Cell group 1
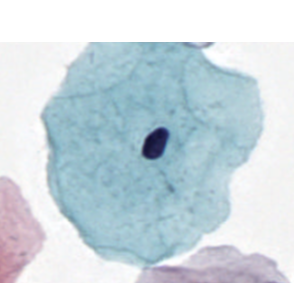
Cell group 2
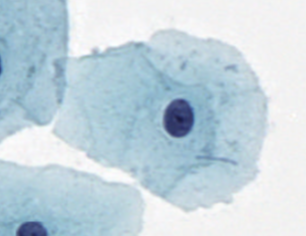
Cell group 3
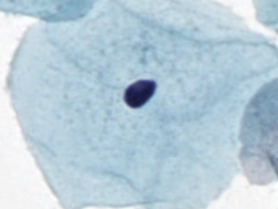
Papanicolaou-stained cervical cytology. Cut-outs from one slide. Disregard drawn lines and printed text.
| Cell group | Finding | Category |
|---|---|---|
| 1 | intermediate squamous cell(s) | normal cellular component |
| 2 | intermediate squamous cell(s) | normal cellular component |
| 3 | superficial squamous cell(s) | normal cellular component |